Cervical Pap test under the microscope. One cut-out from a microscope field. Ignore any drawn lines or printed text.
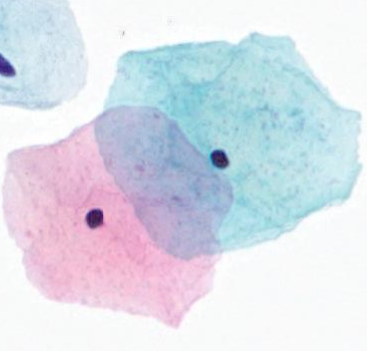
Finding: superficial squamous cell(s)
Category: normal cellular component